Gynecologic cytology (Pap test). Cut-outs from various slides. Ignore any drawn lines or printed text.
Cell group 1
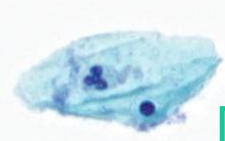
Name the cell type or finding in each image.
The finding here is intermediate squamous cell(s).
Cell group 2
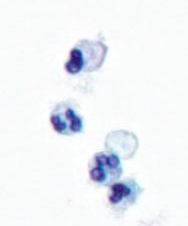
The finding here is neutrophil(s).
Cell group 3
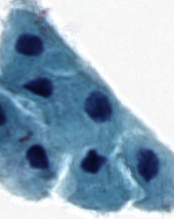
The finding here is squamous metaplasia.
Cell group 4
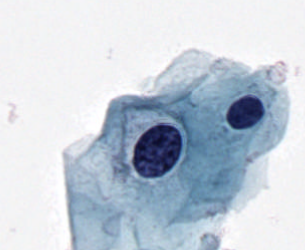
Interpretation: atypical squamous cells of undetermined significance (ASC-US).
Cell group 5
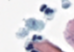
Trichomonas vaginalis. Category: organism.